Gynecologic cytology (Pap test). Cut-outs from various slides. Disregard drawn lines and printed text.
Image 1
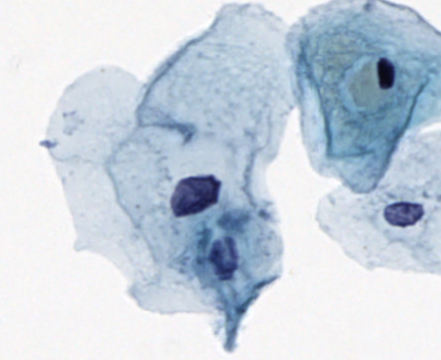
The finding here is intermediate squamous cell(s).
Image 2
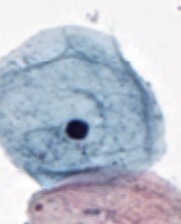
The finding here is superficial squamous cell(s).
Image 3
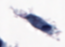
Endocervical glandular cell(s).
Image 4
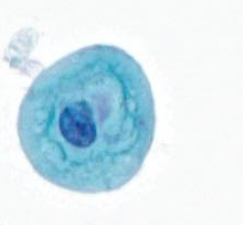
Read as squamous metaplasia.
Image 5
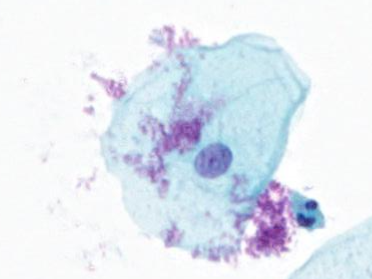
Read as intermediate squamous cell(s).
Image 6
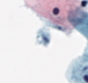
Seen here: Trichomonas vaginalis (category: organism).
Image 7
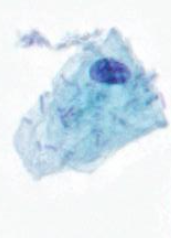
The finding here is intermediate squamous cell(s).
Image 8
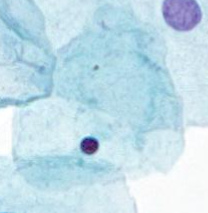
The finding here is superficial squamous cell(s).